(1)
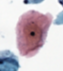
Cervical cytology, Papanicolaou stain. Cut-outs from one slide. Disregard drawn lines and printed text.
Interpretation: superficial squamous cell(s).
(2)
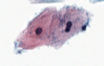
Seen here: superficial squamous cell(s) (category: normal cellular component).
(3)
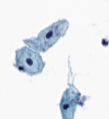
Intermediate squamous cell(s). Category: normal cellular component.
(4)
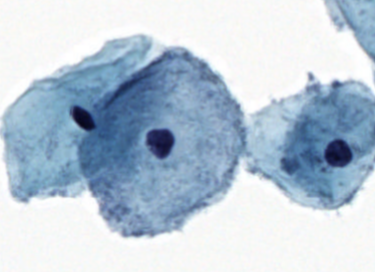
This shows intermediate squamous cell(s).
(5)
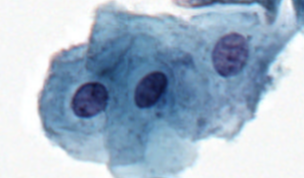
The finding here is intermediate squamous cell(s).
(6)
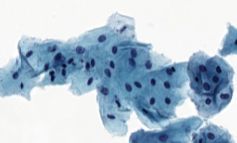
Read as intermediate squamous cell(s).
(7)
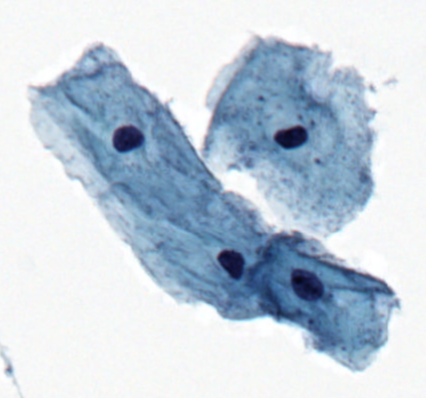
This shows intermediate squamous cell(s).
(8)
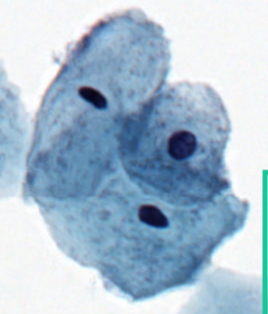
The finding here is intermediate squamous cell(s).